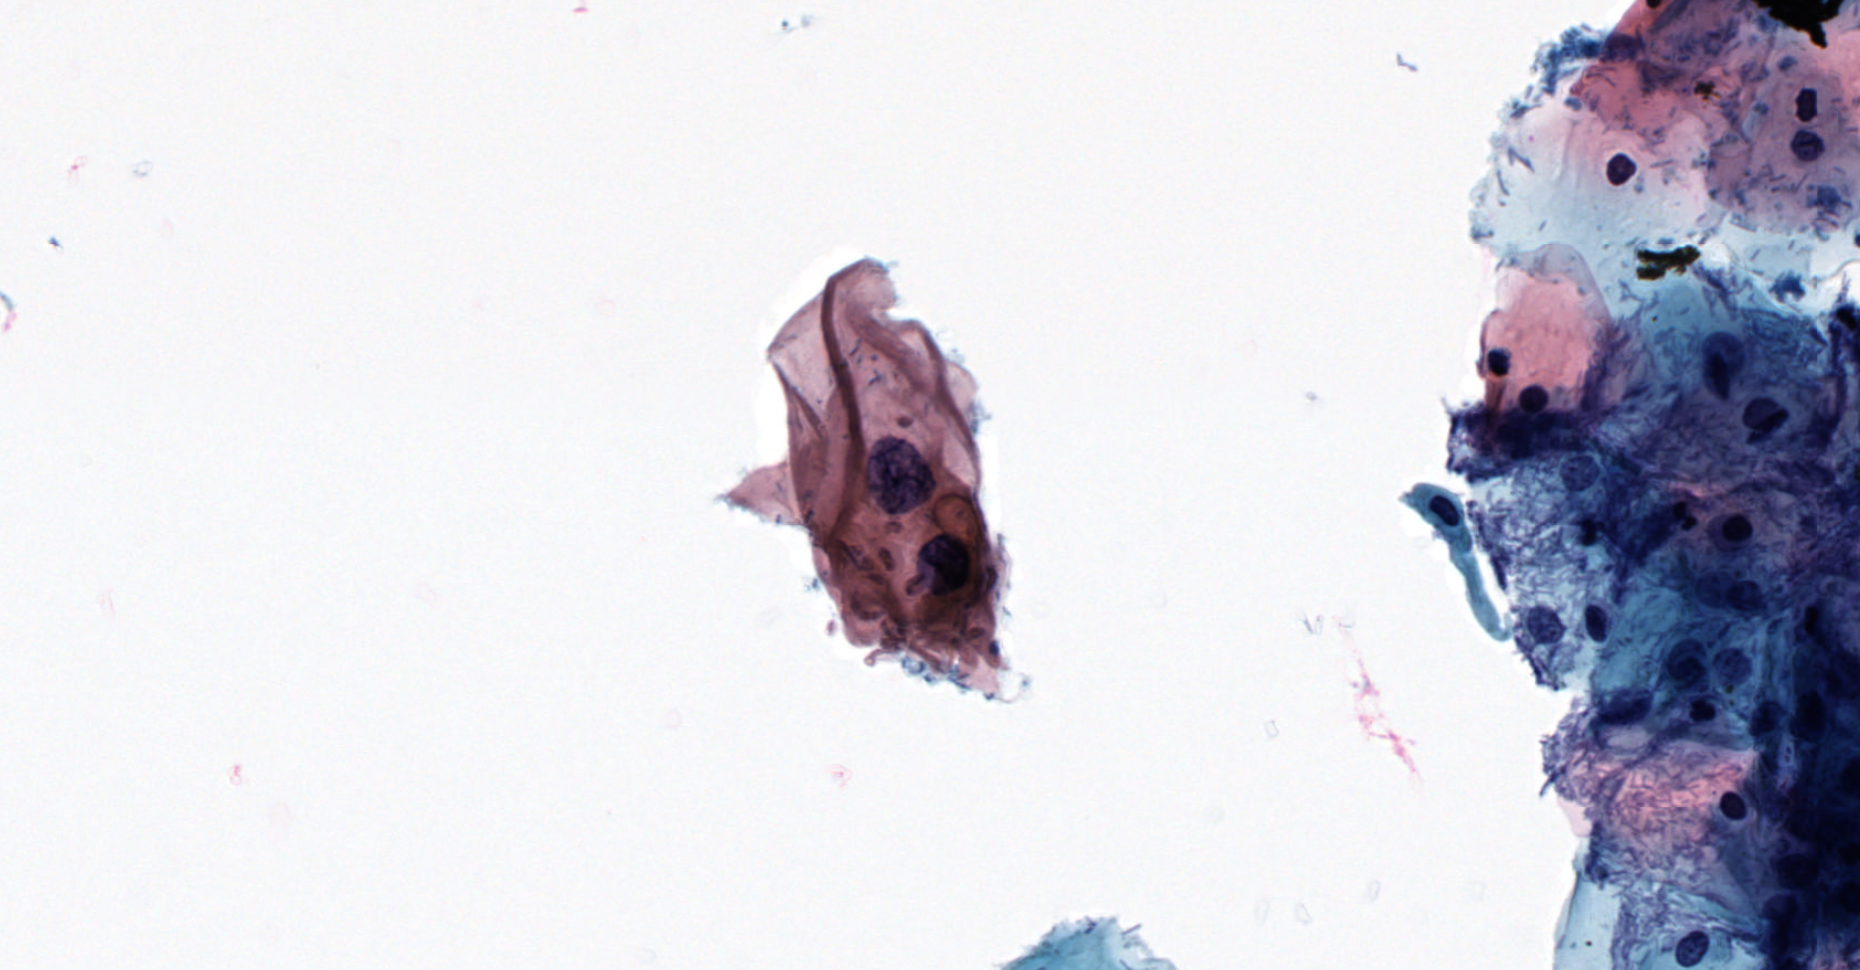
Gynecologic cytology (Pap test).
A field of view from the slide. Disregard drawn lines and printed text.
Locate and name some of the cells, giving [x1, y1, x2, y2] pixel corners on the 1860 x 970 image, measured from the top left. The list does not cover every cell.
Superficial squamous cell(s) at [1403, 0, 1860, 281]
Intermediate squamous cell(s) at [1434, 305, 1860, 970]